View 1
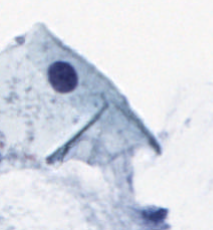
Gynecologic cytology (Pap test).
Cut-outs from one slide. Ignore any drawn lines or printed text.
{"finding": "intermediate squamous cell(s)", "category": "normal cellular component"}
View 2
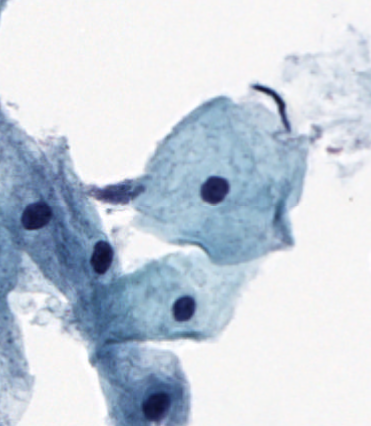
{"finding": "intermediate squamous cell(s)", "category": "normal cellular component"}
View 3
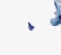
{"finding": "neutrophil(s)"}
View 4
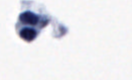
{"finding": "neutrophil(s)"}
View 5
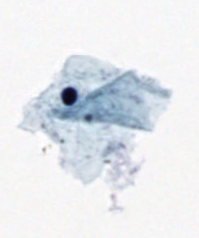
{"finding": "superficial squamous cell(s)", "category": "normal cellular component"}
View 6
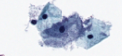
{"finding": "Gardnerella vaginalis", "category": "organism"}
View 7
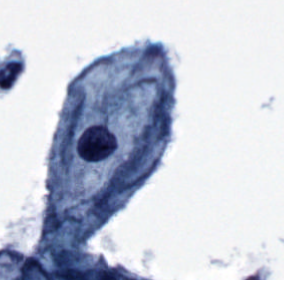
{"finding": "intermediate squamous cell(s)", "category": "normal cellular component"}
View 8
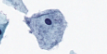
{"finding": "Gardnerella vaginalis", "category": "organism"}